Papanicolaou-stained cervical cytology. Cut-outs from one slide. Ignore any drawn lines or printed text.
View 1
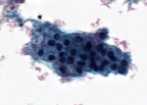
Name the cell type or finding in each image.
Read as endocervical cell(s).
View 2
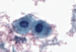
Interpretation: squamous metaplasia.
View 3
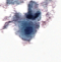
The finding here is squamous metaplasia.